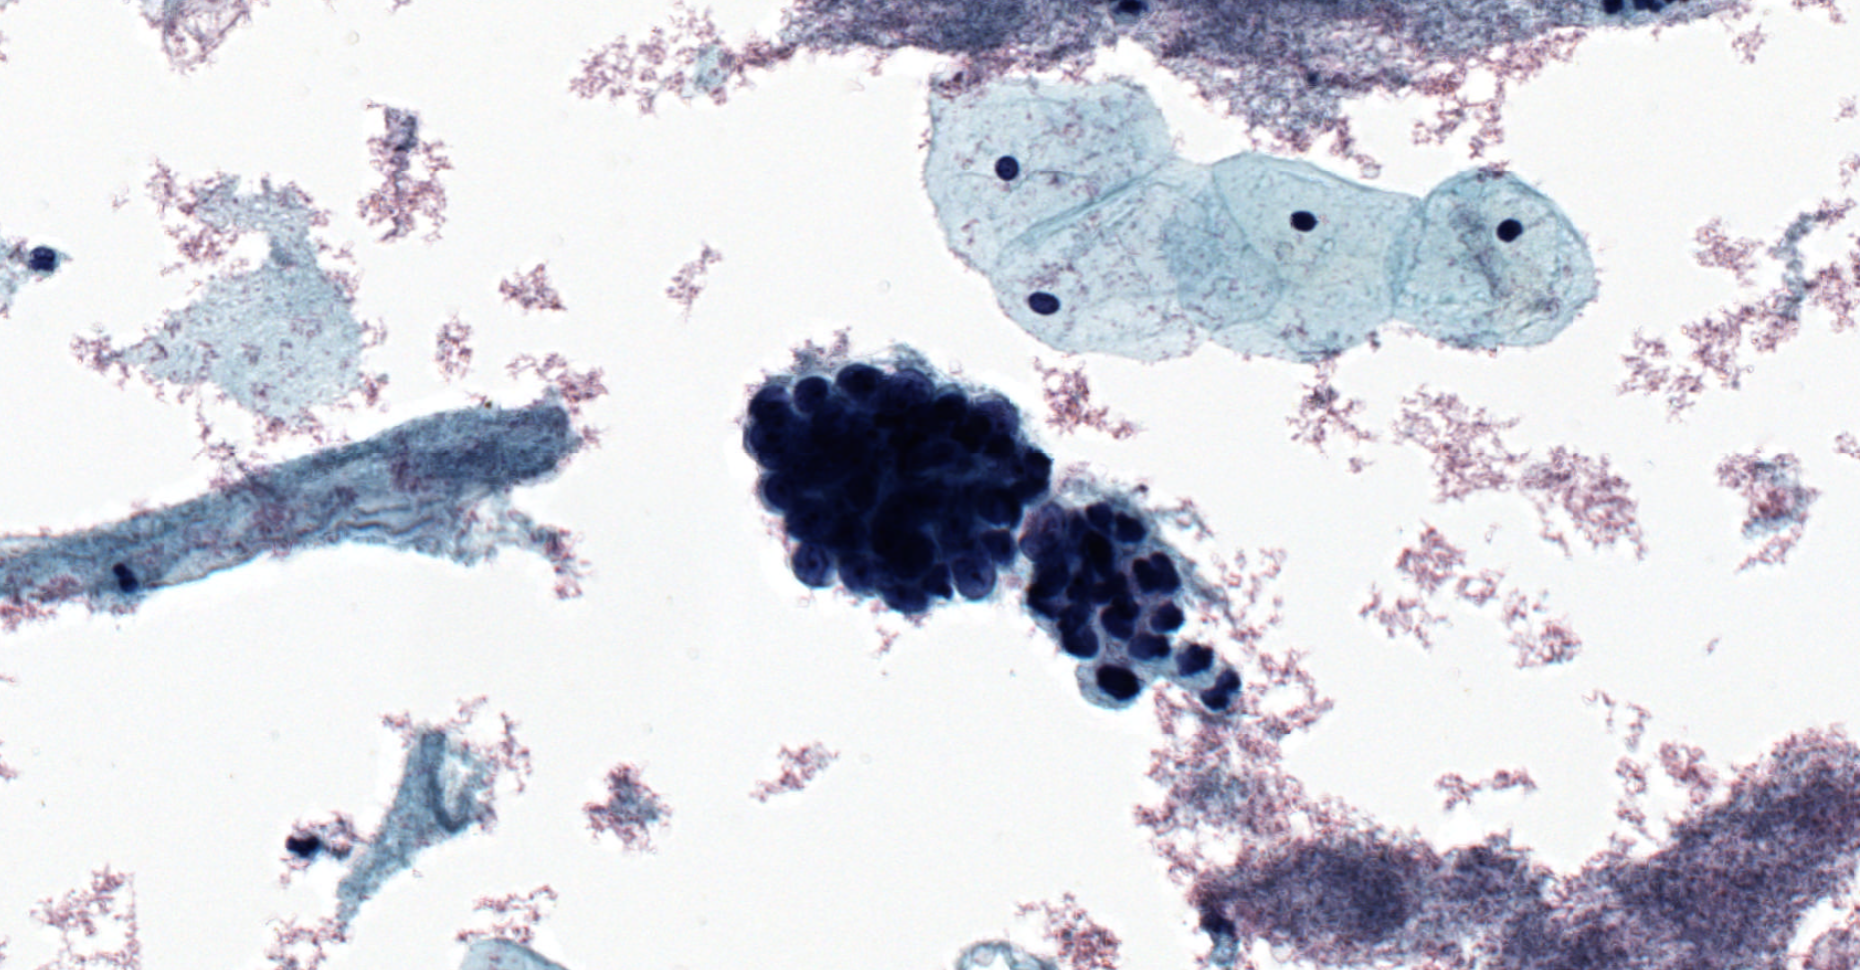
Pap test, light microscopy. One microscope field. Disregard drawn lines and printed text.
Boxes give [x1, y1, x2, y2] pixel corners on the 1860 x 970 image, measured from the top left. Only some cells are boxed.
Endocervical adenocarcinoma at [691, 348, 1295, 762]
Superficial squamous cell(s) at [899, 61, 1641, 346]